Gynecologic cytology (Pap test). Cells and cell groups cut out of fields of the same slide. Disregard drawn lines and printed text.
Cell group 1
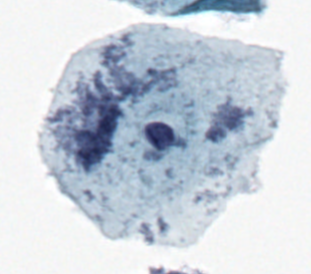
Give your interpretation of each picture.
Superficial squamous cell(s). Category: normal cellular component.
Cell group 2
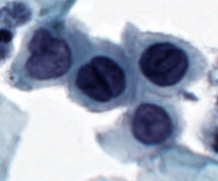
Read as HSIL.
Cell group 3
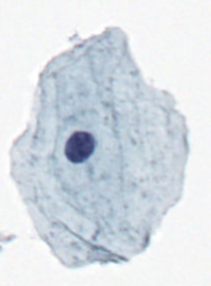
Read as intermediate squamous cell(s).
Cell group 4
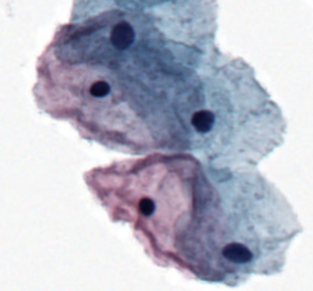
Superficial squamous cell(s).
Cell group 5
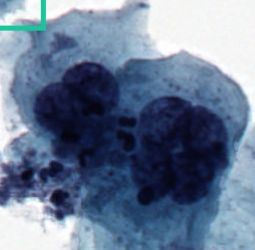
HSIL. Category: epithelial cell abnormality, squamous.
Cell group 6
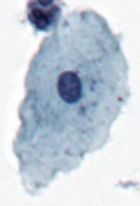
Read as intermediate squamous cell(s).
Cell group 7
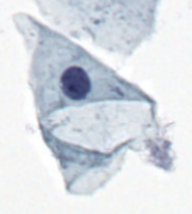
Intermediate squamous cell(s).
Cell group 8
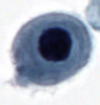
The finding here is atypical squamous cells, cannot exclude HSIL (ASC-H).